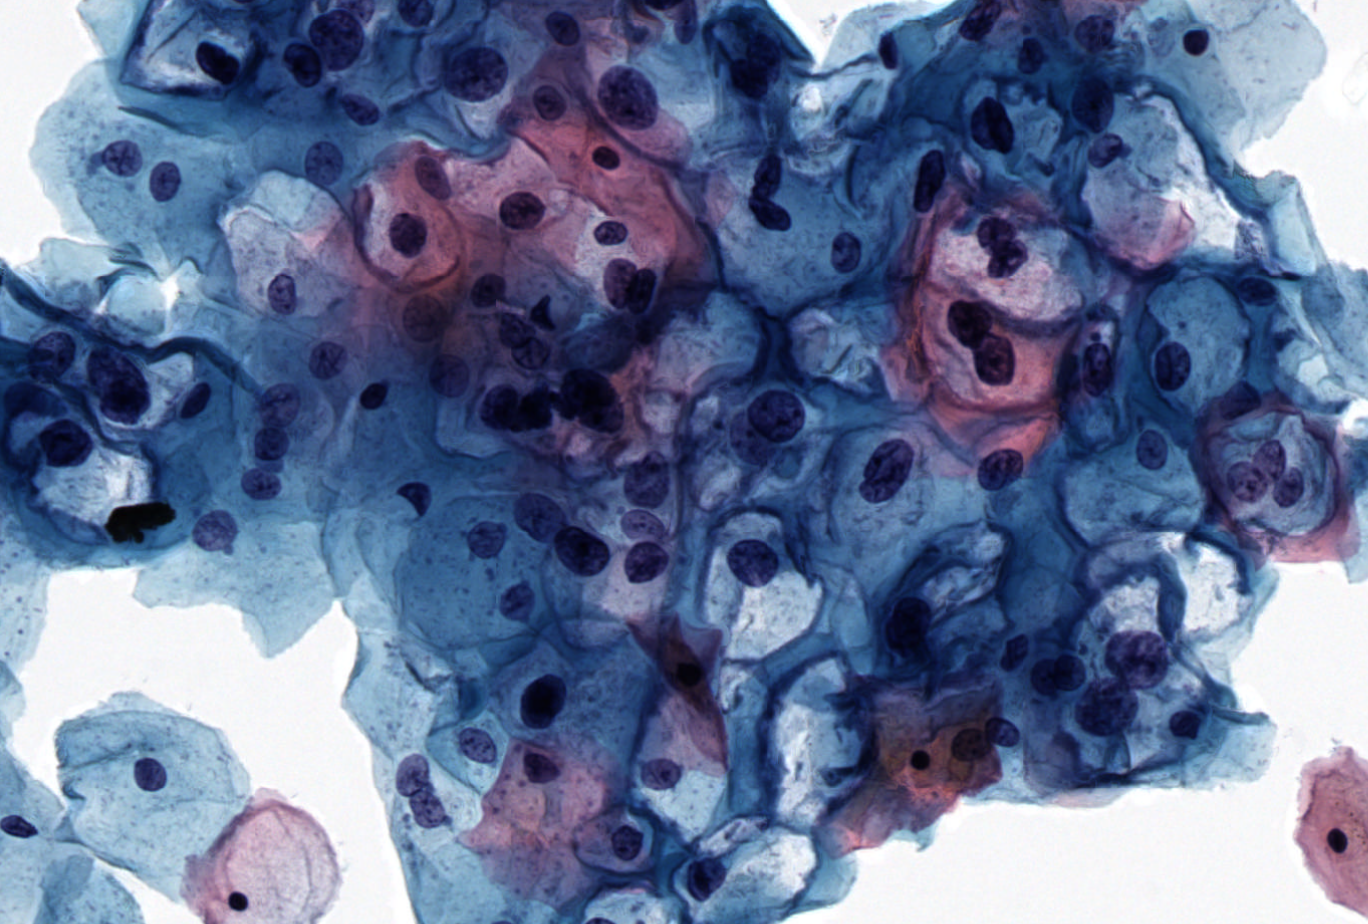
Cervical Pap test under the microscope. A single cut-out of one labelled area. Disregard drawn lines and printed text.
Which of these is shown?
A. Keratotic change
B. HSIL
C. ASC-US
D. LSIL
D. LSIL